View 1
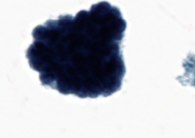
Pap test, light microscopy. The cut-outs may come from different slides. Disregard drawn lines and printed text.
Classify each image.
This shows endometrial cells.
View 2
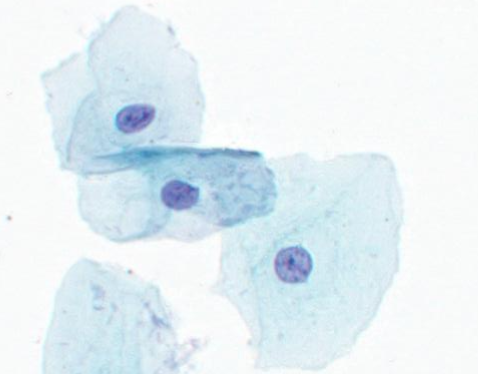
Read as intermediate squamous cell(s).
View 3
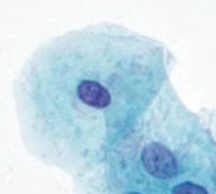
Seen here: intermediate squamous cell(s) (category: normal cellular component).